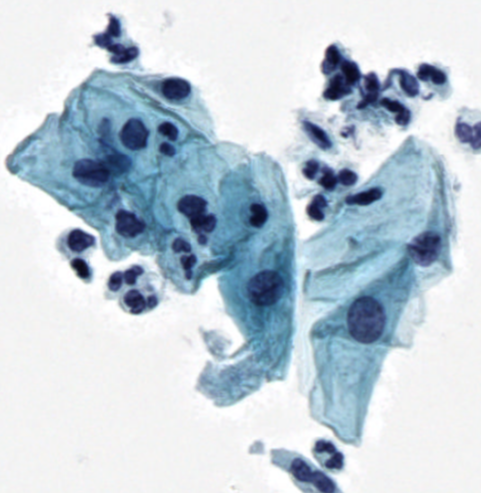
Gynecologic cytology (Pap test).
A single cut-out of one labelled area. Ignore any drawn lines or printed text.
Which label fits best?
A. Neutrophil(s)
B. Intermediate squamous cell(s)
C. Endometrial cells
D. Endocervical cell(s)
B. Intermediate squamous cell(s)